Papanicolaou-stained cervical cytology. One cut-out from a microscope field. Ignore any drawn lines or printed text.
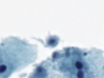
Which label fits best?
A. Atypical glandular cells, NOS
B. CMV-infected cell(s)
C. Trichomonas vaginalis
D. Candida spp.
C. Trichomonas vaginalis